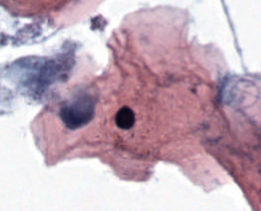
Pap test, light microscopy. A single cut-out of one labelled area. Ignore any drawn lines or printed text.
Superficial squamous cell(s).